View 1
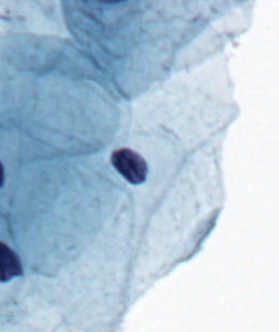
Cervical Pap test under the microscope.
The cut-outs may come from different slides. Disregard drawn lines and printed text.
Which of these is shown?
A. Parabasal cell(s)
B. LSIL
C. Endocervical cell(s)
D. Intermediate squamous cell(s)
D. Intermediate squamous cell(s)
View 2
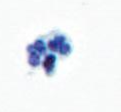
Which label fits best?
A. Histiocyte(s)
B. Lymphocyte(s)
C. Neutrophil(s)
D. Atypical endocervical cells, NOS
C. Neutrophil(s)